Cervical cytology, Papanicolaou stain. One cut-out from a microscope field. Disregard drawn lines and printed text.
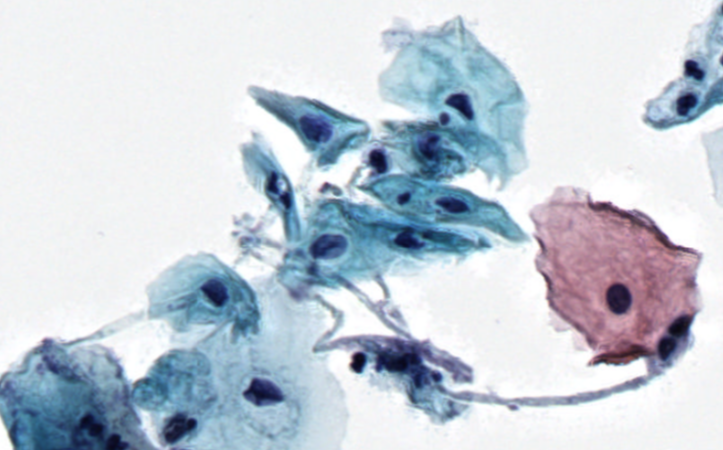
Finding: fungal organisms morphologically consistent with Candida spp.
Category: organism